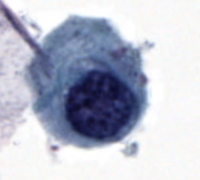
Pap test, light microscopy.
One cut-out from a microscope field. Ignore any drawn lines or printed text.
{"finding": "HSIL", "category": "epithelial cell abnormality, squamous"}